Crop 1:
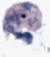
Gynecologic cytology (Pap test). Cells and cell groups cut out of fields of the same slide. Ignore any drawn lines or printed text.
{"finding": "Gardnerella vaginalis", "category": "organism"}
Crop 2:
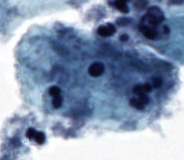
{"finding": "Gardnerella vaginalis", "category": "organism"}